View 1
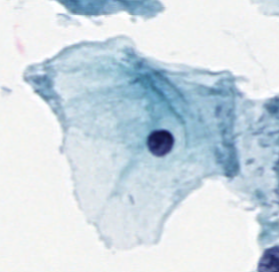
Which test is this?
Pap test, light microscopy.
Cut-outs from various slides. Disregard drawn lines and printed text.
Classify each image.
This shows intermediate squamous cell(s).
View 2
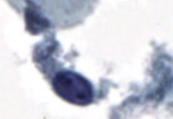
Interpretation: endocervical cell(s).
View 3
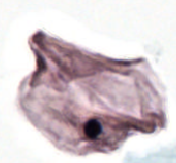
Interpretation: superficial squamous cell(s).
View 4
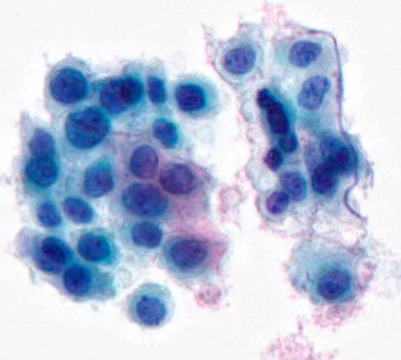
Read as high-grade squamous intraepithelial lesion (HSIL).